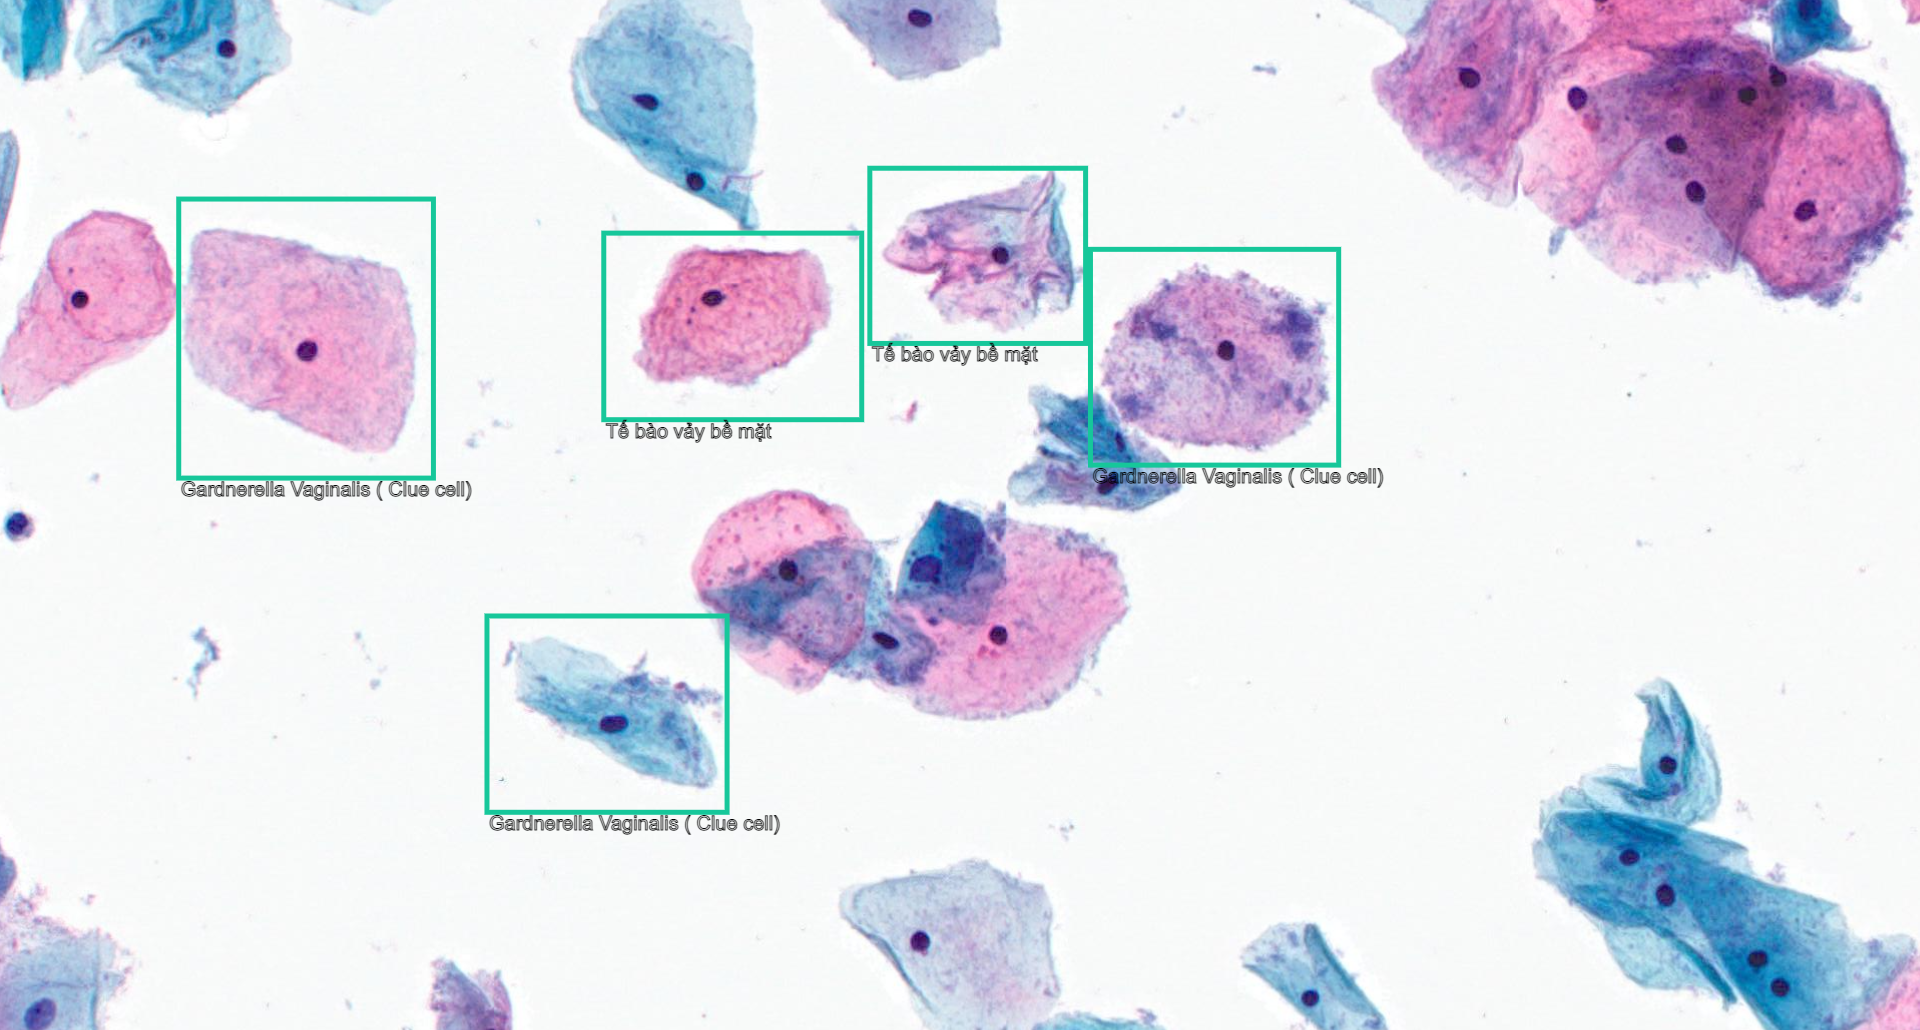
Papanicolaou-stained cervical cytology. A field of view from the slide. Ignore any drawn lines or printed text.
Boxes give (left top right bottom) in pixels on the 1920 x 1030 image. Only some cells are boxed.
Superficial squamous cell(s) at (179 199 433 478)
Gardnerella vaginalis at (487 616 727 812)
Superficial squamous cell(s) at (604 233 862 420)
Superficial squamous cell(s) at (870 168 1086 343)
Gardnerella vaginalis at (1090 249 1339 465)